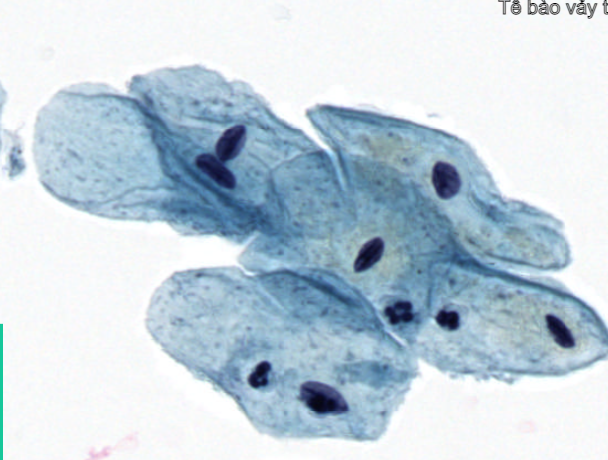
Cervical cytology, Papanicolaou stain.
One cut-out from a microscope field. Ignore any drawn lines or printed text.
The finding here is intermediate squamous cell(s).